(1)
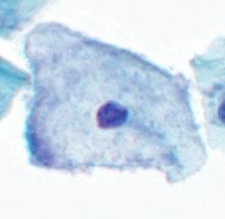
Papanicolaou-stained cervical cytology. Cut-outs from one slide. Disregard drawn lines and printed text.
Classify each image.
Seen here: Gardnerella vaginalis (shift in flora suggestive of bacterial vaginosis) (category: organism).
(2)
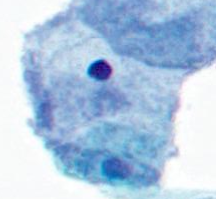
Gardnerella vaginalis (shift in flora suggestive of bacterial vaginosis).